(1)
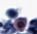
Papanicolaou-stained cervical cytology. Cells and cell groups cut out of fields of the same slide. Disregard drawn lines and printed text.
The finding here is basal cell(s).
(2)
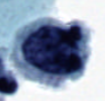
Interpretation: ASC-H.
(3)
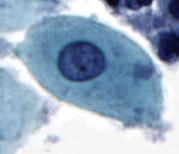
Read as endocervical glandular cell(s).